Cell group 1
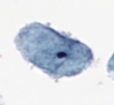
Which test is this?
Cervical cytology, Papanicolaou stain.
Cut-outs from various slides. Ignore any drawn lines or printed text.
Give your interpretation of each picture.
The finding here is Gardnerella vaginalis (shift in flora suggestive of bacterial vaginosis).
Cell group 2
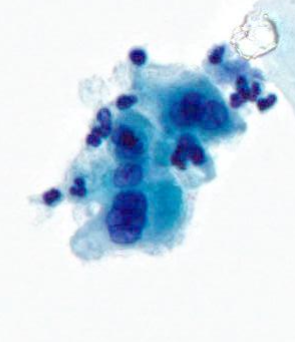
Read as high-grade squamous intraepithelial lesion (HSIL).
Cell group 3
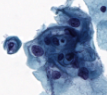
Read as LSIL.
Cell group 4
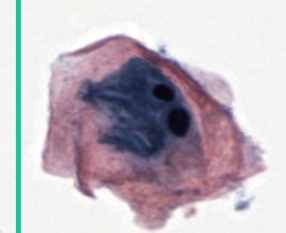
Interpretation: superficial squamous cell(s).